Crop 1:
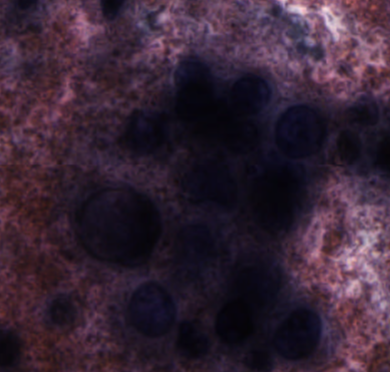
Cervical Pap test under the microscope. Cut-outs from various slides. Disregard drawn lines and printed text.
Squamous cell carcinoma.
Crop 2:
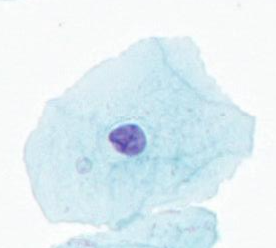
This shows intermediate squamous cell(s).
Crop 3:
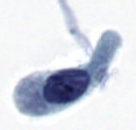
Squamous metaplasia.
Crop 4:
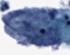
Seen here: Gardnerella vaginalis (shift in flora suggestive of bacterial vaginosis) (category: organism).
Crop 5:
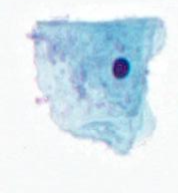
Superficial squamous cell(s). Category: normal cellular component.